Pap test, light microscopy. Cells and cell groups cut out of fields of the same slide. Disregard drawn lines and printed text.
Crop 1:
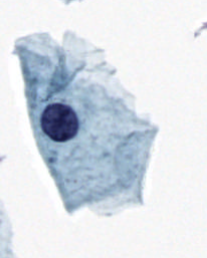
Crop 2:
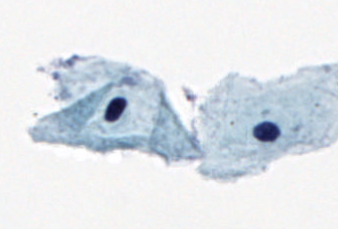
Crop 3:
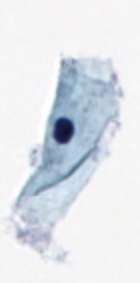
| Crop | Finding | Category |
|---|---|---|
| 1 | intermediate squamous cell(s) | normal cellular component |
| 2 | intermediate squamous cell(s) | normal cellular component |
| 3 | intermediate squamous cell(s) | normal cellular component |